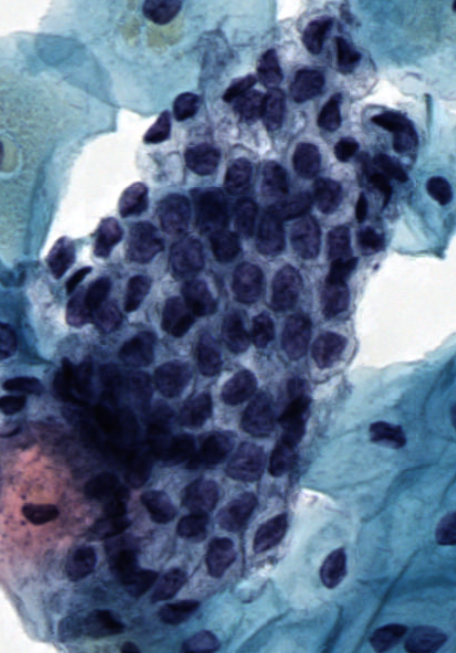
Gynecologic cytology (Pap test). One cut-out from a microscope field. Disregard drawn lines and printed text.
Finding: endocervical glandular cell(s)
Category: normal cellular component